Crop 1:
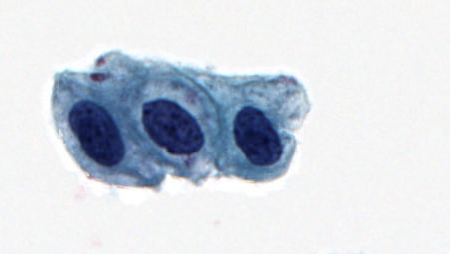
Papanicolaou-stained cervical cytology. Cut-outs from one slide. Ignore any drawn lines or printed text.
The finding here is low-grade squamous intraepithelial lesion (LSIL).
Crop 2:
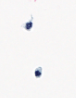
Read as polymorphonuclear neutrophil(s).
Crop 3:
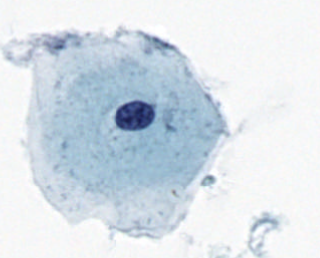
Read as intermediate squamous cell(s).
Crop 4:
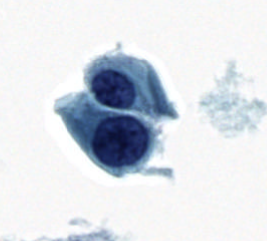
Read as squamous metaplasia.
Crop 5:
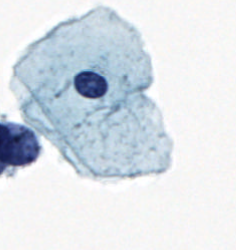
Intermediate squamous cell(s).
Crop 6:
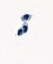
Read as polymorphonuclear neutrophil(s).